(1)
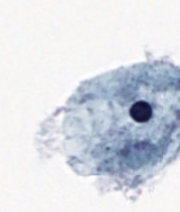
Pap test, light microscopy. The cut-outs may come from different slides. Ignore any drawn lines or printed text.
{"finding": "intermediate squamous cell(s)", "category": "normal cellular component"}
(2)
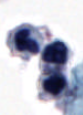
{"finding": "neutrophil(s)"}
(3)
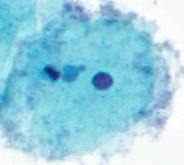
{"finding": "Gardnerella vaginalis", "category": "organism"}
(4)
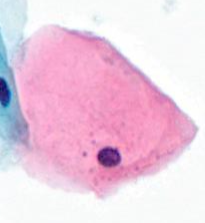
{"finding": "superficial squamous cell(s)", "category": "normal cellular component"}
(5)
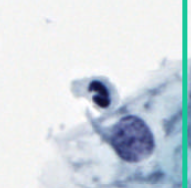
{"finding": "neutrophil(s)"}